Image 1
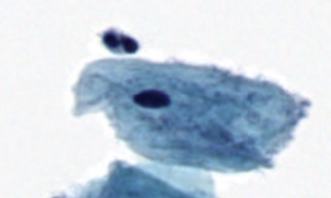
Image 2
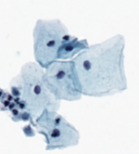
Cervical cytology, Papanicolaou stain.
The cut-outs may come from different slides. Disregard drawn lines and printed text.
Image 1: superficial squamous cell(s)
Image 2: basal cell(s)